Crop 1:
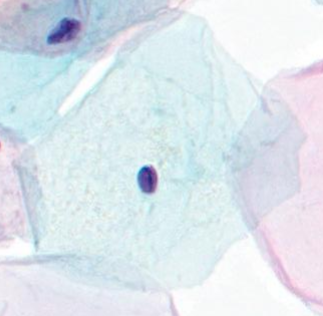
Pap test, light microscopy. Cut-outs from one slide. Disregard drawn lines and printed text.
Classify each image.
This shows superficial squamous cell(s).
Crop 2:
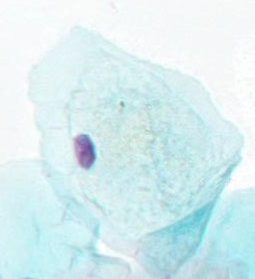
Intermediate squamous cell(s). Category: normal cellular component.
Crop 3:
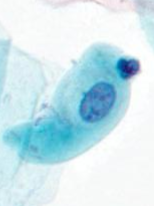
The finding here is squamous metaplasia.
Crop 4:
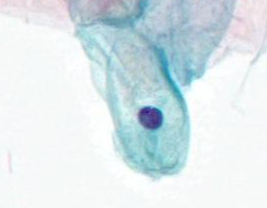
The finding here is superficial squamous cell(s).
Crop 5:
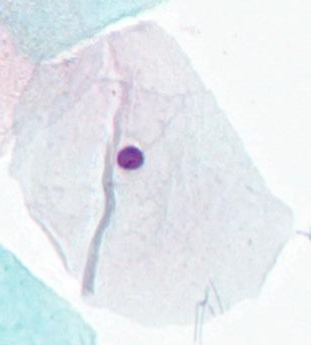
Superficial squamous cell(s). Category: normal cellular component.
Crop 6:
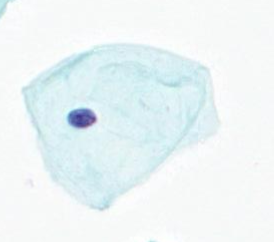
Read as intermediate squamous cell(s).
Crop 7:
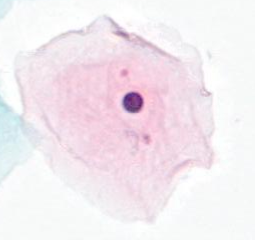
Read as superficial squamous cell(s).
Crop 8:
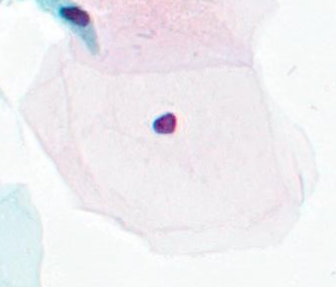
Superficial squamous cell(s). Category: normal cellular component.